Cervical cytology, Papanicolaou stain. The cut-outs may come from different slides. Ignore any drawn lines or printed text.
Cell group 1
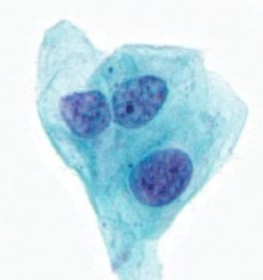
LSIL.
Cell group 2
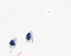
Interpretation: polymorphonuclear neutrophil(s).
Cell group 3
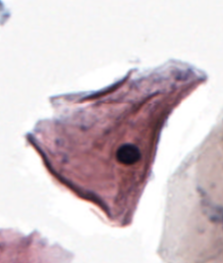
Read as superficial squamous cell(s).
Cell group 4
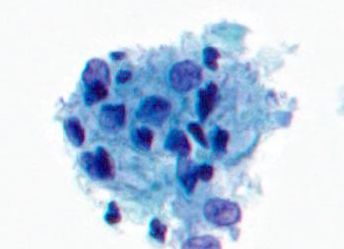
This shows LSIL.
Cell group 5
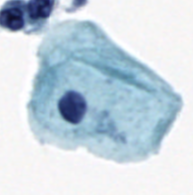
Interpretation: intermediate squamous cell(s).
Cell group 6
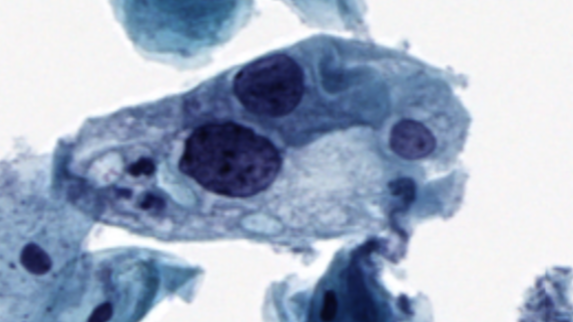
The finding here is LSIL.
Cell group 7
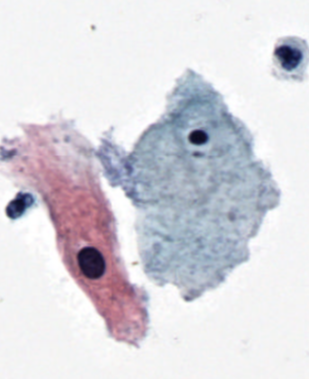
Read as superficial squamous cell(s).
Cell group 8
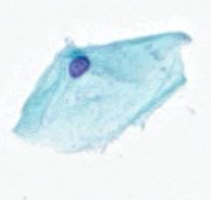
Intermediate squamous cell(s). Category: normal cellular component.